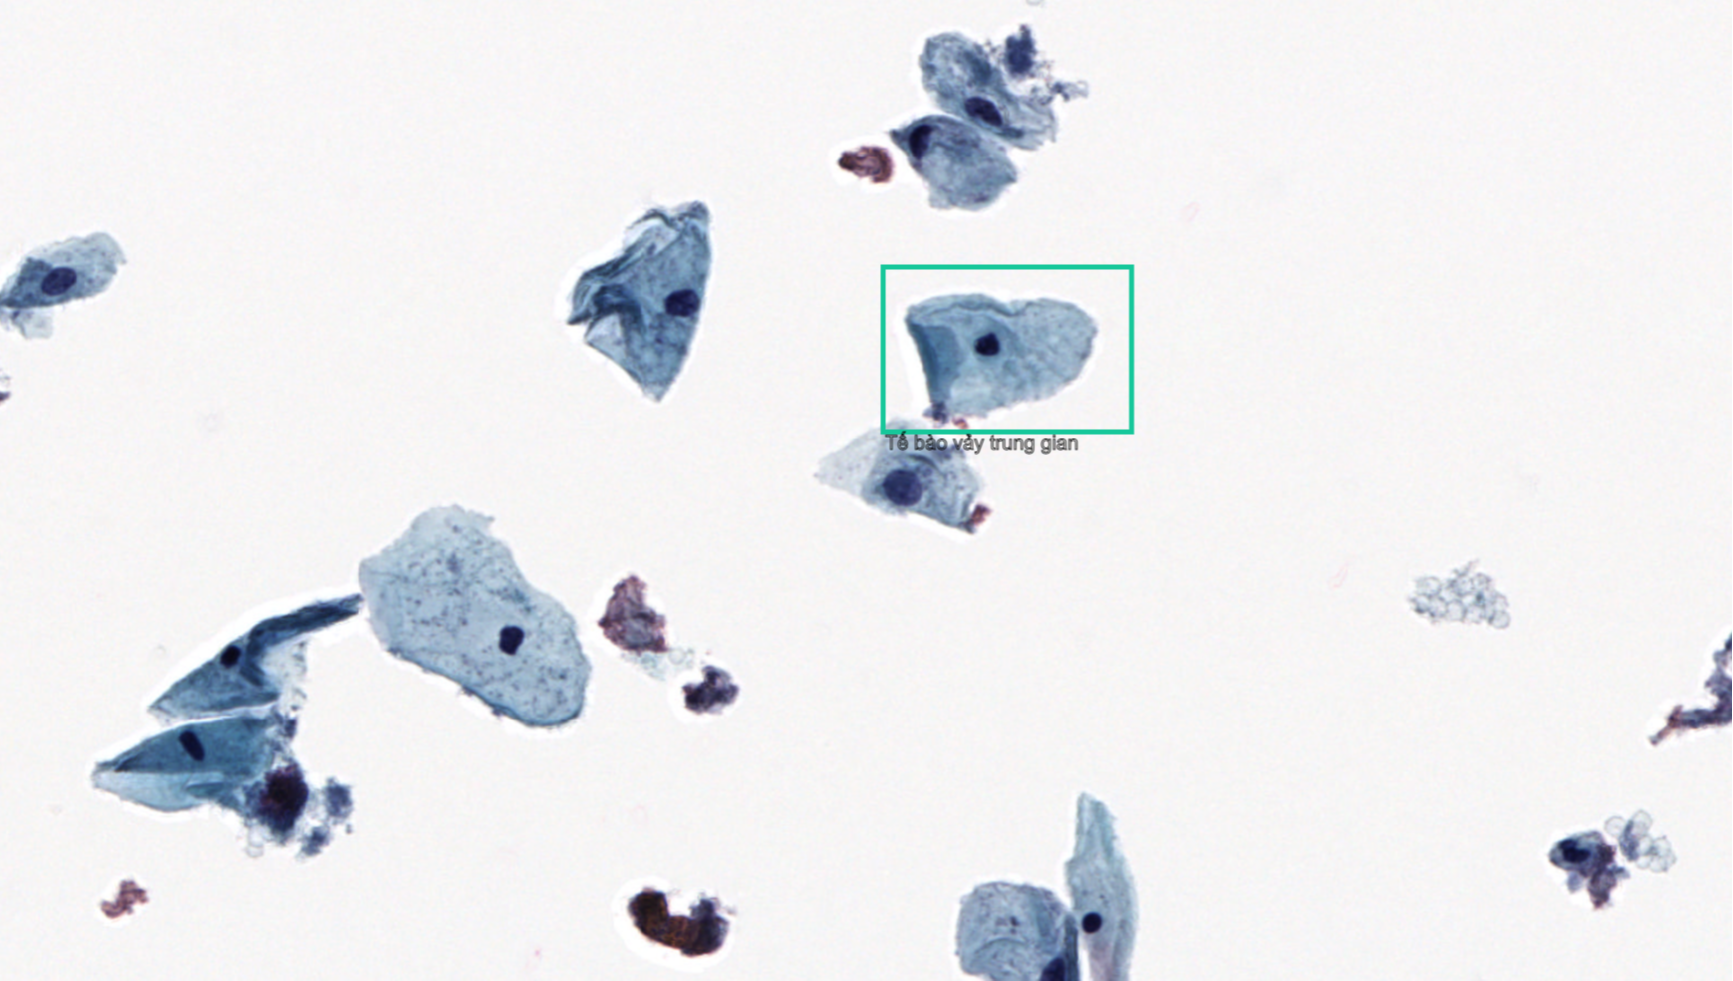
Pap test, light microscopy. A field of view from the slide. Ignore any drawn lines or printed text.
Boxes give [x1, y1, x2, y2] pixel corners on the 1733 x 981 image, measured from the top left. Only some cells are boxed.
- [6, 204, 155, 347]: intermediate squamous cell(s)
- [79, 699, 324, 825]: superficial squamous cell(s)
- [108, 573, 368, 732]: intermediate squamous cell(s)
- [318, 492, 629, 768]: intermediate squamous cell(s)
- [523, 172, 784, 426]: intermediate squamous cell(s)
- [821, 400, 1032, 579]: atypical squamous cells of undetermined significance (ASC-US)
- [884, 268, 1132, 432]: superficial squamous cell(s)
- [1028, 760, 1181, 974]: superficial squamous cell(s)